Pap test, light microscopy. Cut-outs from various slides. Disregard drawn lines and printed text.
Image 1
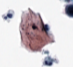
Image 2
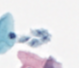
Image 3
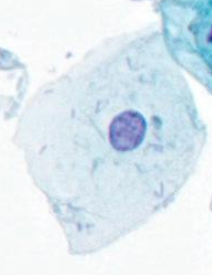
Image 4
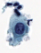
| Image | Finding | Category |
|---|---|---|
| 1 | superficial squamous cell(s) | normal cellular component |
| 2 | Trichomonas vaginalis | organism |
| 3 | intermediate squamous cell(s) | normal cellular component |
| 4 | LSIL | epithelial cell abnormality, squamous |